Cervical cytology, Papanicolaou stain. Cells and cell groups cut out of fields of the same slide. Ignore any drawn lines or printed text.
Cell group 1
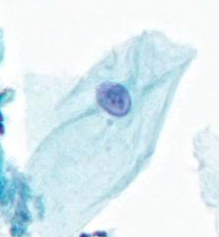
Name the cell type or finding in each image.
Intermediate squamous cell(s). Category: normal cellular component.
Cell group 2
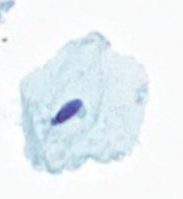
Interpretation: intermediate squamous cell(s).
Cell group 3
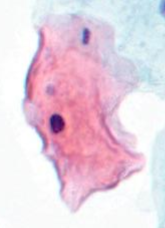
Read as superficial squamous cell(s).
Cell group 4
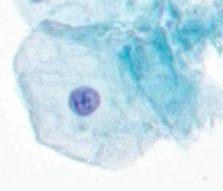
Read as intermediate squamous cell(s).